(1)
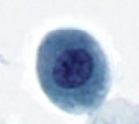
Cervical cytology, Papanicolaou stain.
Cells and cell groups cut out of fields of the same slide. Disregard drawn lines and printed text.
This shows squamous metaplasia.
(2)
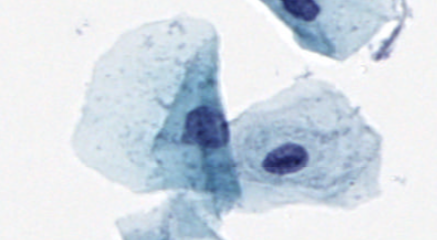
Read as intermediate squamous cell(s).
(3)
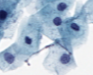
Read as fungal organisms morphologically consistent with Candida spp.
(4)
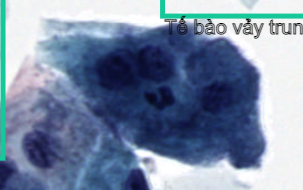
Read as intermediate squamous cell(s).
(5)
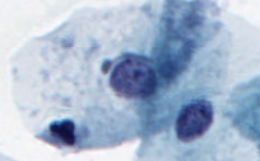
This shows fungal organisms morphologically consistent with Candida spp.
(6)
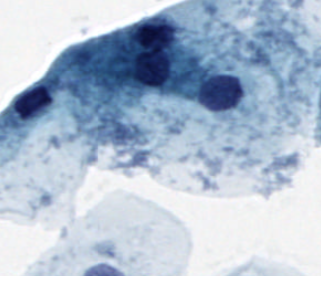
This shows intermediate squamous cell(s).
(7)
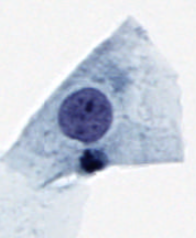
The finding here is intermediate squamous cell(s).
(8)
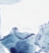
Fungal organisms morphologically consistent with Candida spp.